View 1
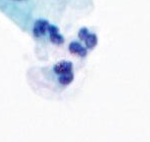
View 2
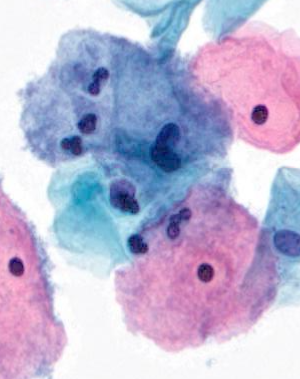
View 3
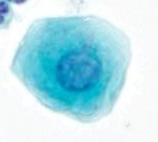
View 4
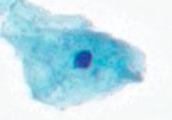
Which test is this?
Cervical Pap test under the microscope.
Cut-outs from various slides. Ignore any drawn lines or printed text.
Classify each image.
View 1: neutrophil(s)
View 2: shift in flora suggestive of bacterial vaginosis
View 3: parabasal cell(s)
View 4: intermediate squamous cell(s)